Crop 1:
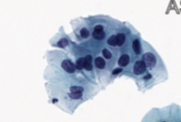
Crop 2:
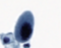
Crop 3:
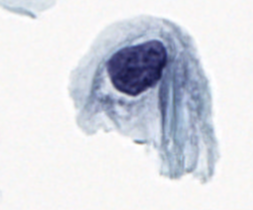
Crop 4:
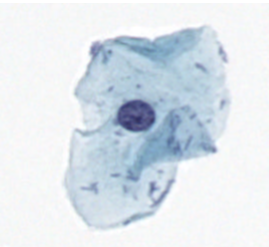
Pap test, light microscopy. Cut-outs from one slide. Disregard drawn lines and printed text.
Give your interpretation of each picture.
Crop 1: high-grade squamous intraepithelial lesion (HSIL)
Crop 2: ASC-H
Crop 3: low-grade squamous intraepithelial lesion (LSIL)
Crop 4: intermediate squamous cell(s)